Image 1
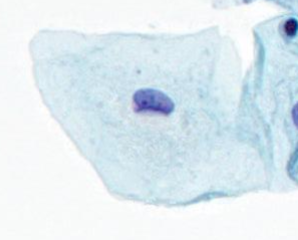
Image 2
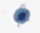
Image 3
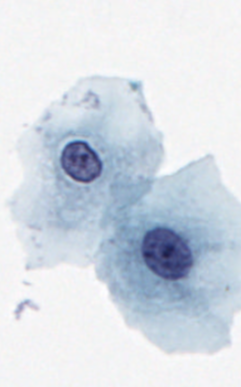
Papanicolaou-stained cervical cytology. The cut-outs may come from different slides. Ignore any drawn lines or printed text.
Image 1: intermediate squamous cell(s)
Image 2: basal cell(s)
Image 3: intermediate squamous cell(s)